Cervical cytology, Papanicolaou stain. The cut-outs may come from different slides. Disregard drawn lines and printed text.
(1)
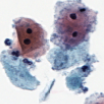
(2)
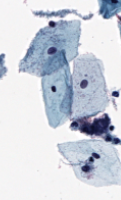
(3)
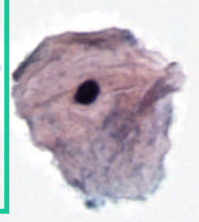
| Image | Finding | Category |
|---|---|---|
| 1 | shift in flora suggestive of bacterial vaginosis | organism |
| 2 | intermediate squamous cell(s) | normal cellular component |
| 3 | superficial squamous cell(s) | normal cellular component |